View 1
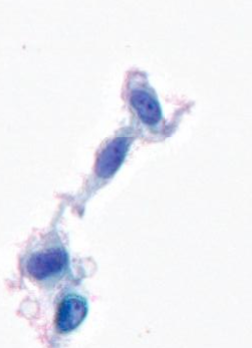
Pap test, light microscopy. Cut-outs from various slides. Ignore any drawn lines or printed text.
Read as high-grade squamous intraepithelial lesion (HSIL).
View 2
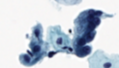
Seen here: endocervical cell(s) (category: normal cellular component).
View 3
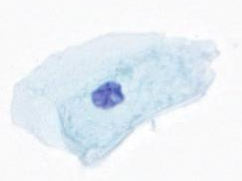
Interpretation: intermediate squamous cell(s).
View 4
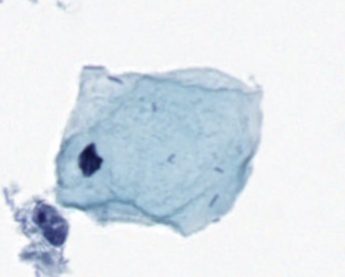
Read as superficial squamous cell(s).